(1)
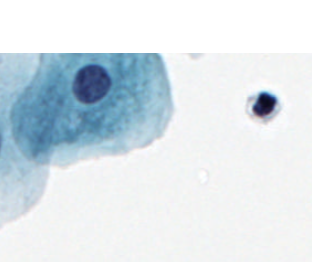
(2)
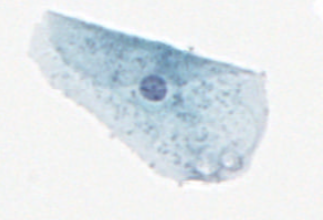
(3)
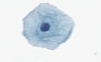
Papanicolaou-stained cervical cytology.
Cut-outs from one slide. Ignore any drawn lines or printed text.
Image 1: squamous metaplasia
Image 2: intermediate squamous cell(s)
Image 3: intermediate squamous cell(s)